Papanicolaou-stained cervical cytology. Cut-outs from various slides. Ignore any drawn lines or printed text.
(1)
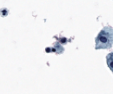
Trichomonas vaginalis.
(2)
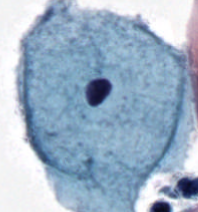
Superficial squamous cell(s).
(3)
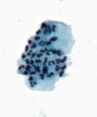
Neutrophil(s).
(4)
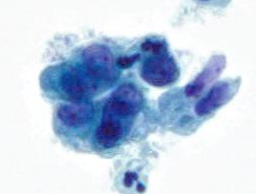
Seen here: endocervical cell(s) (category: normal cellular component).
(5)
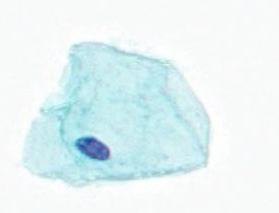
This shows intermediate squamous cell(s).
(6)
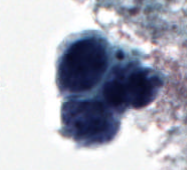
High-grade squamous intraepithelial lesion (HSIL).
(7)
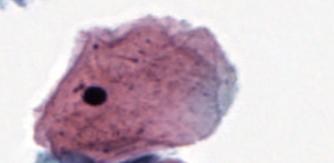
Superficial squamous cell(s). Category: normal cellular component.
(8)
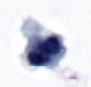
This shows superficial squamous cell(s).